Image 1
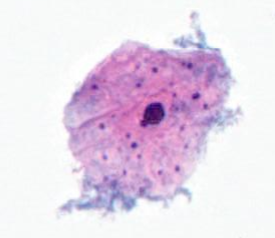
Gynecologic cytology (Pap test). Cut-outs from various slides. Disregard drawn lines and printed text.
{"finding": "superficial squamous cell(s)", "category": "normal cellular component"}
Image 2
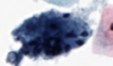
{"finding": "Gardnerella vaginalis", "category": "organism"}
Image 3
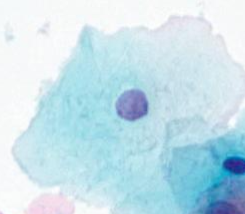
{"finding": "intermediate squamous cell(s)", "category": "normal cellular component"}
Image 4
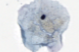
{"finding": "superficial squamous cell(s)", "category": "normal cellular component"}
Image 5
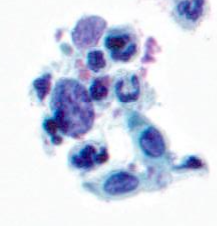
{"finding": "HSIL", "category": "epithelial cell abnormality, squamous"}
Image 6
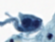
{"finding": "squamous metaplasia", "category": "non-neoplastic finding"}